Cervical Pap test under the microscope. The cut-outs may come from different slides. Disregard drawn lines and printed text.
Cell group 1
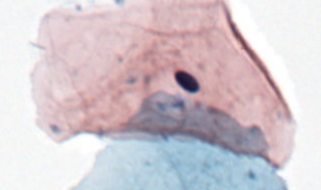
Finding: superficial squamous cell(s)
Category: normal cellular component
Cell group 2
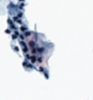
Finding: neutrophil(s)
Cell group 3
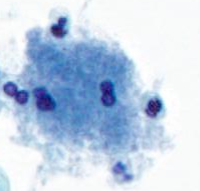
Finding: neutrophil(s)
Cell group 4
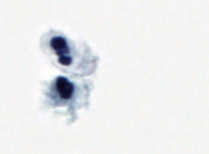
Finding: neutrophil(s)